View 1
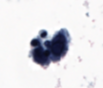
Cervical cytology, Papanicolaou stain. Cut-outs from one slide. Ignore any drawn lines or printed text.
{"finding": "HSV-infected cell(s)", "category": "organism"}
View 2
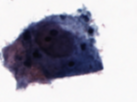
{"finding": "Gardnerella vaginalis", "category": "organism"}
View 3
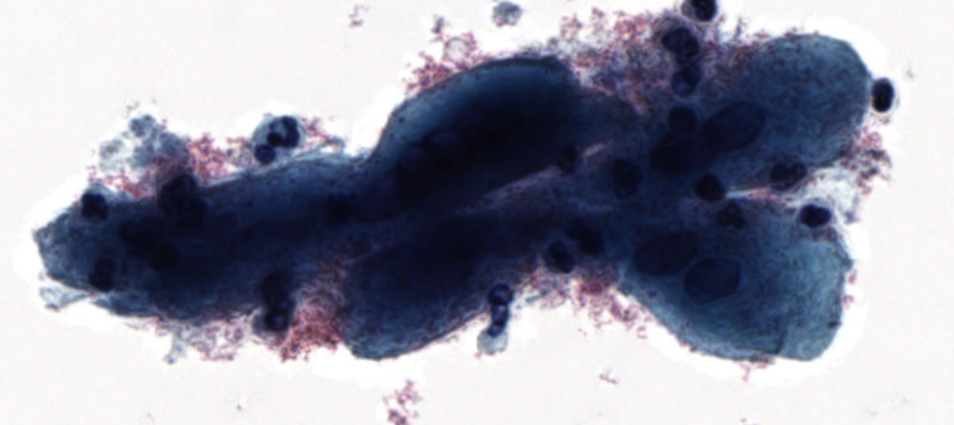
{"finding": "HSV-infected cell(s)", "category": "organism"}
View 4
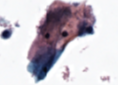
{"finding": "Gardnerella vaginalis", "category": "organism"}